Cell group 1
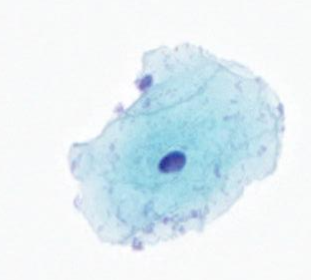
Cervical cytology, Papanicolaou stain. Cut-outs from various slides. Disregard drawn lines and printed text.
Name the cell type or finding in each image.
The finding here is intermediate squamous cell(s).
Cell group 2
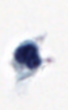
Read as neutrophil(s).
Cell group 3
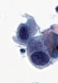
Interpretation: high-grade squamous intraepithelial lesion (HSIL).
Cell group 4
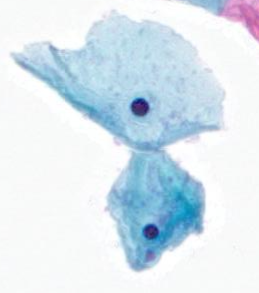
Seen here: superficial squamous cell(s) (category: normal cellular component).
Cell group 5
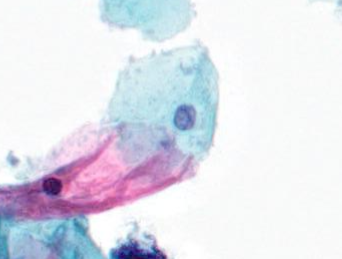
Seen here: superficial squamous cell(s) (category: normal cellular component).